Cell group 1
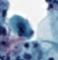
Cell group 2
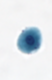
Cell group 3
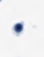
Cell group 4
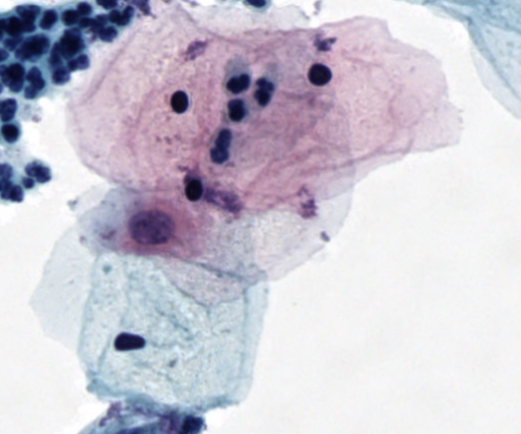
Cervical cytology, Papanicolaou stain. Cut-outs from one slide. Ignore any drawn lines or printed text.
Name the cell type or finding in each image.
Cell group 1: squamous metaplasia
Cell group 2: squamous metaplasia
Cell group 3: histiocyte(s)
Cell group 4: superficial squamous cell(s)